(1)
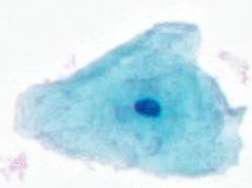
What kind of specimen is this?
Pap test, light microscopy.
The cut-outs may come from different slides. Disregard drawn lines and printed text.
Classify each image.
Seen here: superficial squamous cell(s) (category: normal cellular component).
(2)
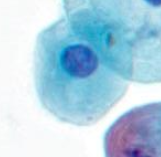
Seen here: parabasal cell(s) (category: normal cellular component).
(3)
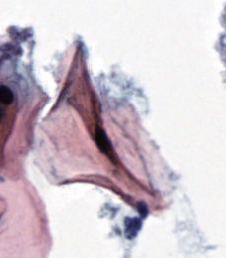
Interpretation: superficial squamous cell(s).
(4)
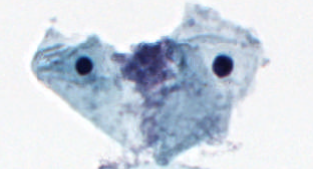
Seen here: parabasal cell(s) (category: normal cellular component).
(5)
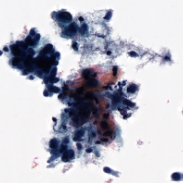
The finding here is atypical squamous cells, cannot exclude HSIL (ASC-H).